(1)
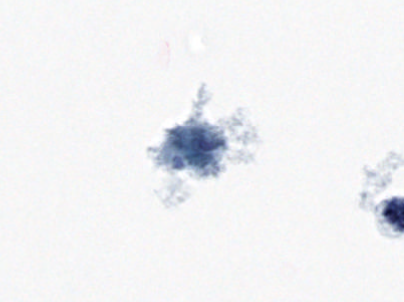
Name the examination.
Gynecologic cytology (Pap test).
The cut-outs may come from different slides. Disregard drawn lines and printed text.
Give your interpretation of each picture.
Interpretation: Trichomonas vaginalis.
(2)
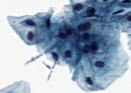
This shows Candida spp.